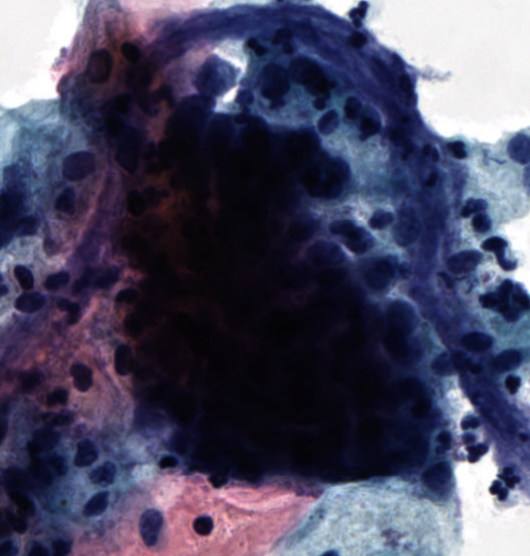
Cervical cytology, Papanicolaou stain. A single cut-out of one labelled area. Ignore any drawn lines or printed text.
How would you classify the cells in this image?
This shows endometrial cells.